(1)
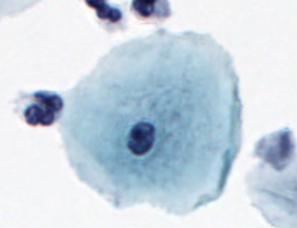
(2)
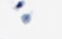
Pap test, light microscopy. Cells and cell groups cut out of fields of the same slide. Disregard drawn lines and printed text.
Image 1: intermediate squamous cell(s)
Image 2: Trichomonas vaginalis